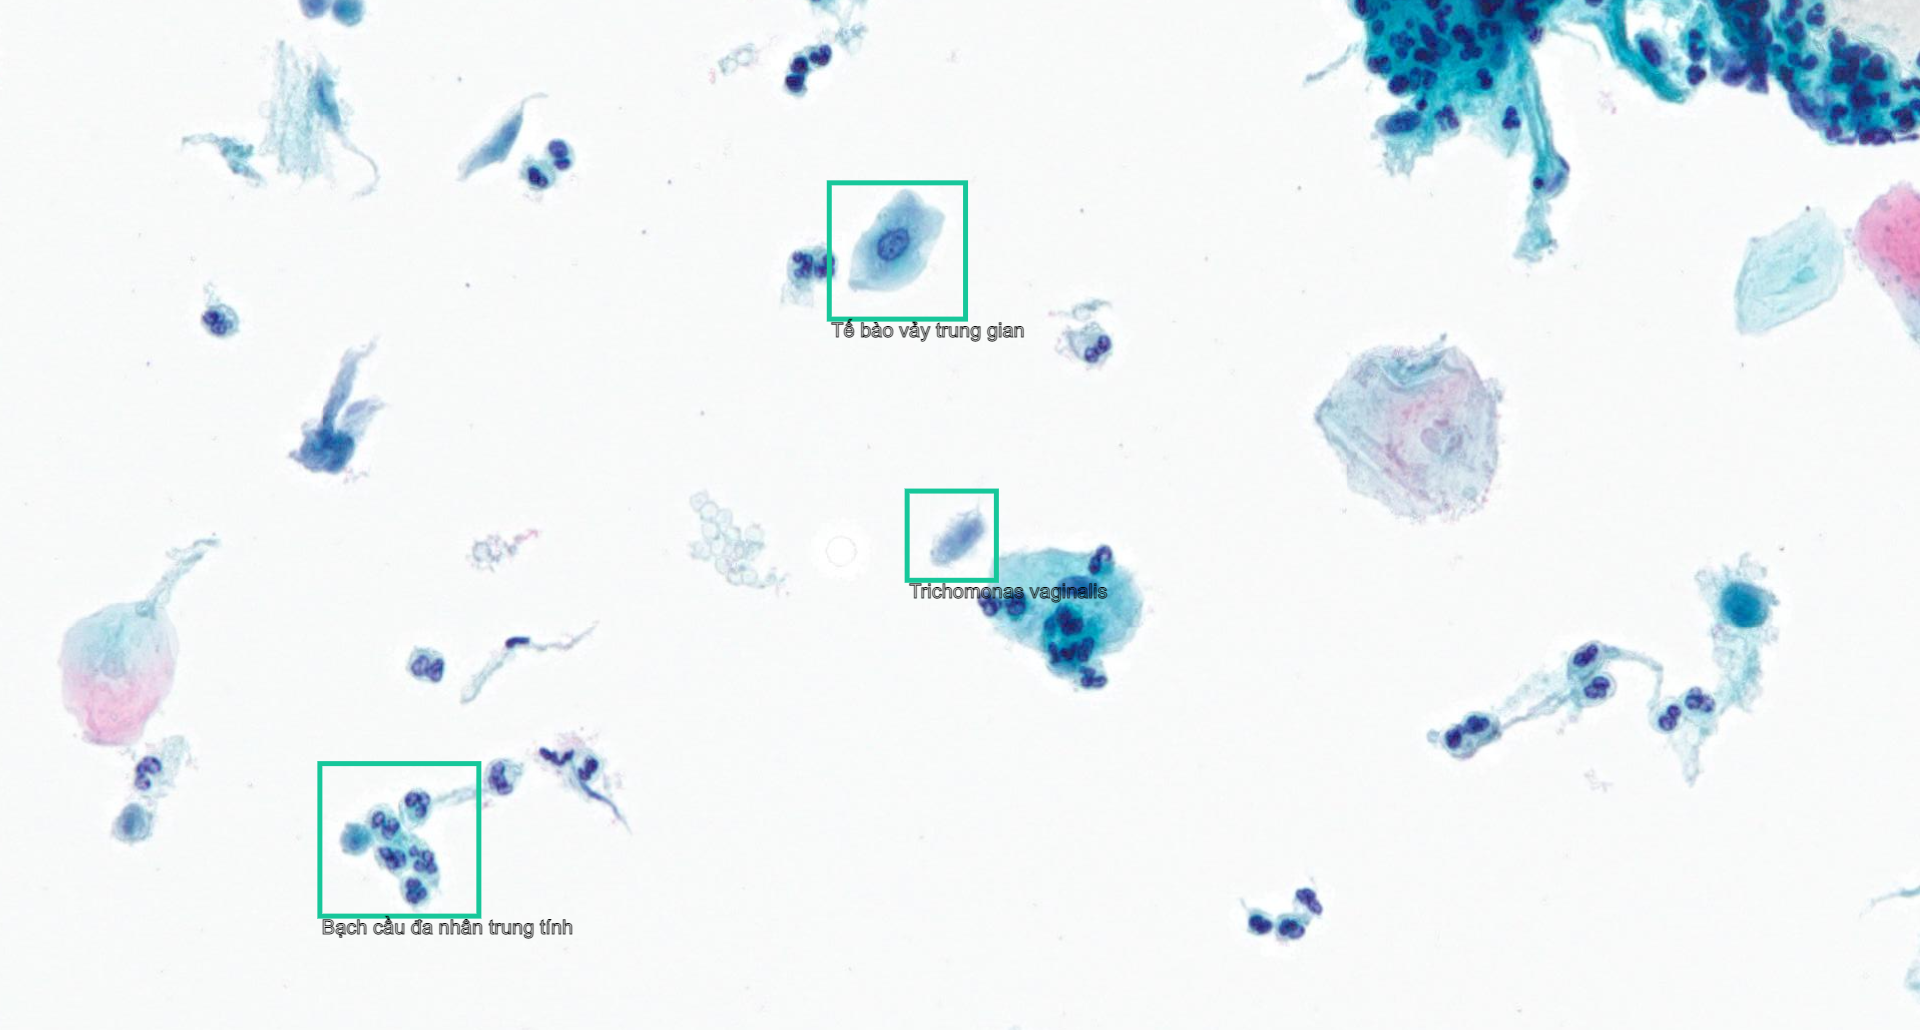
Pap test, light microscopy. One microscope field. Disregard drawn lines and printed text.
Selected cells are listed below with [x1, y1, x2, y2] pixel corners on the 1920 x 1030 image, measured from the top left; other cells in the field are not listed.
Polymorphonuclear neutrophil(s) at [320, 764, 479, 916]
Polymorphonuclear neutrophil(s) at [484, 94, 601, 230]
Intermediate squamous cell(s) at [829, 183, 966, 319]
Trichomonas vaginalis at [907, 491, 996, 580]
Polymorphonuclear neutrophil(s) at [1199, 822, 1345, 970]
Intermediate squamous cell(s) at [1314, 313, 1524, 567]
Polymorphonuclear neutrophil(s) at [1423, 691, 1532, 804]